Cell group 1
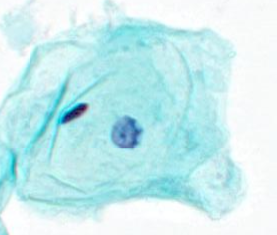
Cervical Pap test under the microscope.
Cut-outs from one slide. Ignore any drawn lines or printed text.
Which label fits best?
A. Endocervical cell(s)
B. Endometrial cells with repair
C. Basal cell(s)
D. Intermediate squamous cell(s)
D. Intermediate squamous cell(s)
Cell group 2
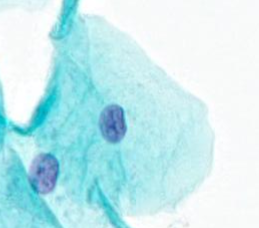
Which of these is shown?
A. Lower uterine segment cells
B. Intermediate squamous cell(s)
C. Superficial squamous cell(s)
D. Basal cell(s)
B. Intermediate squamous cell(s)